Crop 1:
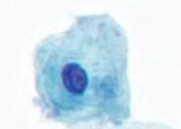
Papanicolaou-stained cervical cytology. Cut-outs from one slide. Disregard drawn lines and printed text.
This shows ASC-US.
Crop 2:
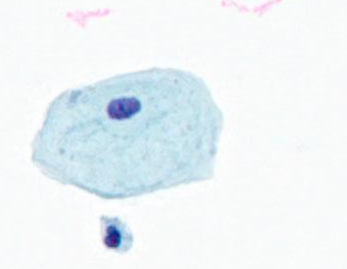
Intermediate squamous cell(s). Category: normal cellular component.
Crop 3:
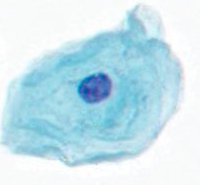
Seen here: intermediate squamous cell(s) (category: normal cellular component).
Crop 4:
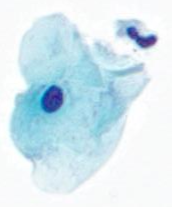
Intermediate squamous cell(s).
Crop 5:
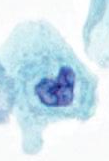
Read as low-grade squamous intraepithelial lesion (LSIL).